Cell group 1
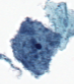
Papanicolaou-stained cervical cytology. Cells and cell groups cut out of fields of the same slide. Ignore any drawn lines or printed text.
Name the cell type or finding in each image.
Seen here: Gardnerella vaginalis (shift in flora suggestive of bacterial vaginosis) (category: organism).
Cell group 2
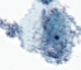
Interpretation: Gardnerella vaginalis (shift in flora suggestive of bacterial vaginosis).
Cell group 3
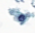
Neutrophil(s).
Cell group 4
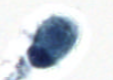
Read as endocervical cell(s).
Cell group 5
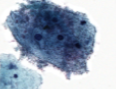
Seen here: Gardnerella vaginalis (shift in flora suggestive of bacterial vaginosis) (category: organism).
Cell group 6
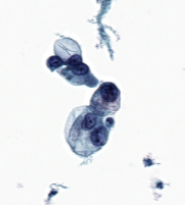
Interpretation: atypical glandular cells, favor neoplastic (AGC-FN).
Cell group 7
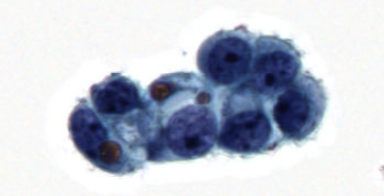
Interpretation: atypical endocervical cells, favor neoplastic.
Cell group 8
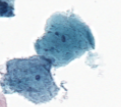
Gardnerella vaginalis (shift in flora suggestive of bacterial vaginosis). Category: organism.